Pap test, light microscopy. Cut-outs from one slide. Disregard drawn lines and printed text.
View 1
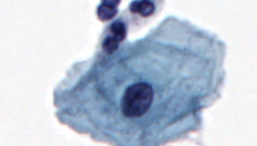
Finding: intermediate squamous cell(s)
Category: normal cellular component
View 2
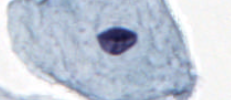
Finding: intermediate squamous cell(s)
Category: normal cellular component
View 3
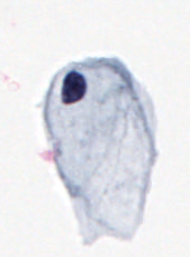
Finding: intermediate squamous cell(s)
Category: normal cellular component
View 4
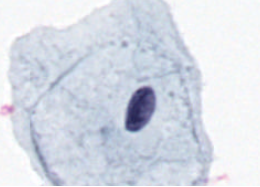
Finding: intermediate squamous cell(s)
Category: normal cellular component
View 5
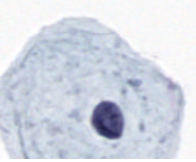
Finding: intermediate squamous cell(s)
Category: normal cellular component
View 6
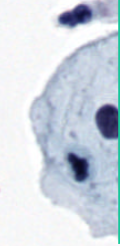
Finding: intermediate squamous cell(s)
Category: normal cellular component
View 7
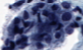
Finding: atypical squamous cells, cannot exclude HSIL (ASC-H)
Category: epithelial cell abnormality, squamous
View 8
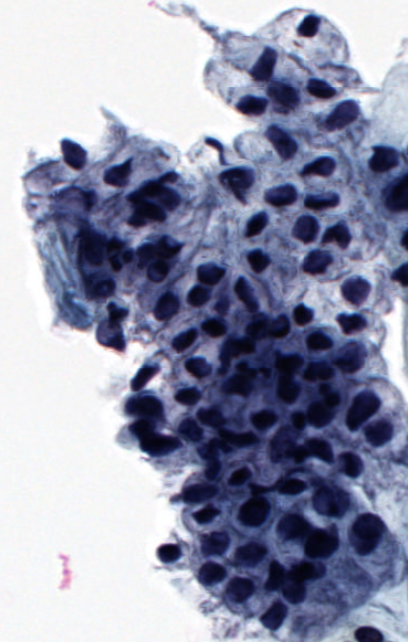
Finding: endocervical cell(s)
Category: normal cellular component